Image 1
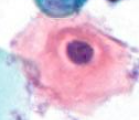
Papanicolaou-stained cervical cytology.
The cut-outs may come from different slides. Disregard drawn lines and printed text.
Finding: superficial squamous cell(s)
Category: normal cellular component
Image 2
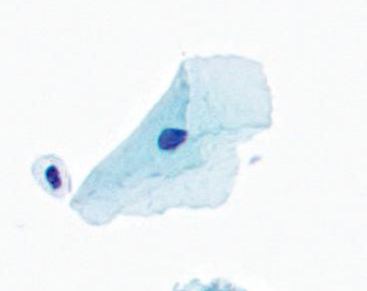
Finding: superficial squamous cell(s)
Category: normal cellular component